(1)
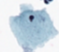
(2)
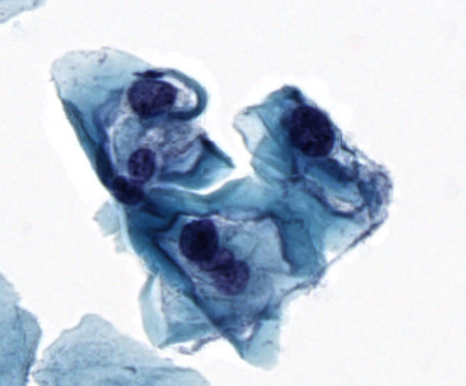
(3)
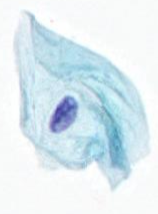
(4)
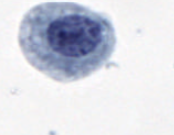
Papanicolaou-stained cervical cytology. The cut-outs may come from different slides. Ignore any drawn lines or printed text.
{"image_1": "intermediate squamous cell(s)", "image_2": "LSIL", "image_3": "intermediate squamous cell(s)", "image_4": "parabasal cell(s)"}